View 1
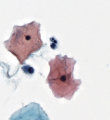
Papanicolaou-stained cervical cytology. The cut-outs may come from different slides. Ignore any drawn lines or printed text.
Read as superficial squamous cell(s).
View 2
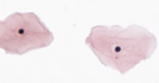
Seen here: superficial squamous cell(s) (category: normal cellular component).
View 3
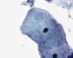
Read as Gardnerella vaginalis (shift in flora suggestive of bacterial vaginosis).
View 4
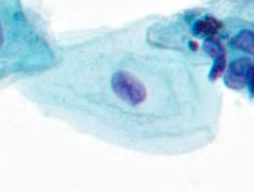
Intermediate squamous cell(s). Category: normal cellular component.
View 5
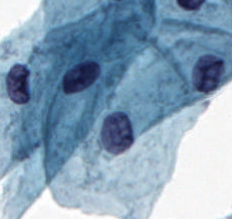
Intermediate squamous cell(s).
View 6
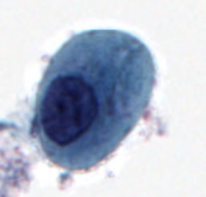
Atypical squamous cells, cannot exclude HSIL (ASC-H). Category: epithelial cell abnormality, squamous.